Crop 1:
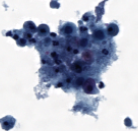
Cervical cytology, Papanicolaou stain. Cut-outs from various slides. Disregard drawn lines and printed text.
Read as parabasal cell(s).
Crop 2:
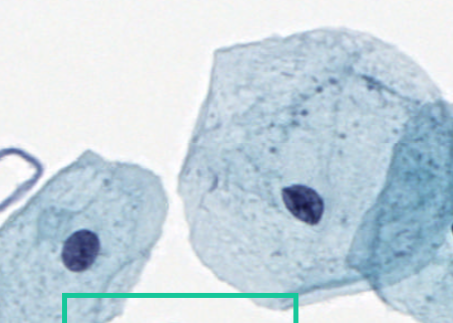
Intermediate squamous cell(s). Category: normal cellular component.
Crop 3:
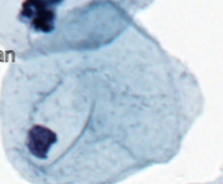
Intermediate squamous cell(s). Category: normal cellular component.
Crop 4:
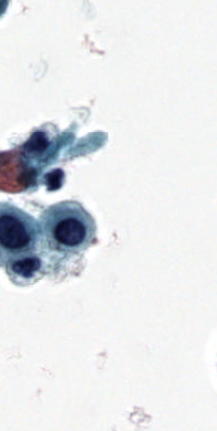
The finding here is ASC-H.
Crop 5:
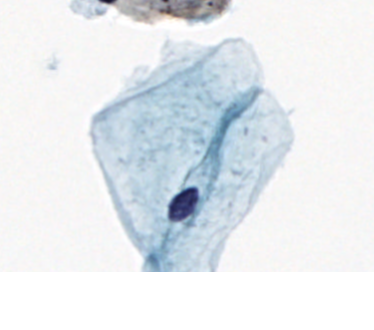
Interpretation: intermediate squamous cell(s).